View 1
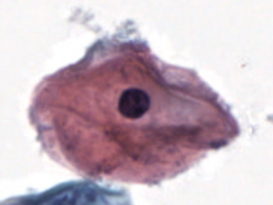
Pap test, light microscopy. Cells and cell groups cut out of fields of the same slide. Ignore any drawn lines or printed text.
Read as superficial squamous cell(s).
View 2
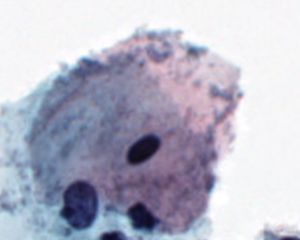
The finding here is superficial squamous cell(s).
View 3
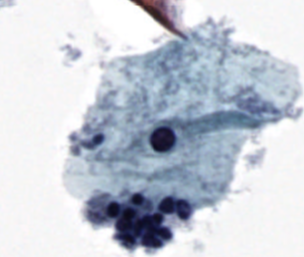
Read as shift in flora suggestive of bacterial vaginosis.
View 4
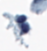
Endocervical glandular cell(s). Category: normal cellular component.